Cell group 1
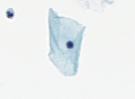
Cervical Pap test under the microscope.
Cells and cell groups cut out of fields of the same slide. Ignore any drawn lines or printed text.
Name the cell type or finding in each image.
This shows intermediate squamous cell(s).
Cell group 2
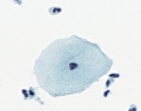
Intermediate squamous cell(s). Category: normal cellular component.